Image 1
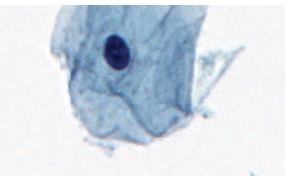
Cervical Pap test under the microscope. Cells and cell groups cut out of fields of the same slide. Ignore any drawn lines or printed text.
Finding: intermediate squamous cell(s)
Category: normal cellular component
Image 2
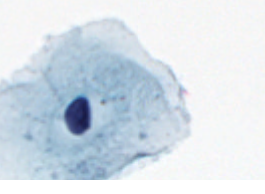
Finding: intermediate squamous cell(s)
Category: normal cellular component
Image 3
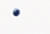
Finding: polymorphonuclear neutrophil(s)
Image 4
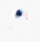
Finding: polymorphonuclear neutrophil(s)
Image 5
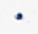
Finding: polymorphonuclear neutrophil(s)
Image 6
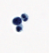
Finding: polymorphonuclear neutrophil(s)
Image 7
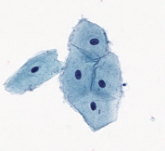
Finding: intermediate squamous cell(s)
Category: normal cellular component
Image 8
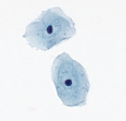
Finding: intermediate squamous cell(s)
Category: normal cellular component